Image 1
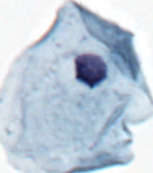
Cervical cytology, Papanicolaou stain.
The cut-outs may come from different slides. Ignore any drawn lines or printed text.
Read as intermediate squamous cell(s).
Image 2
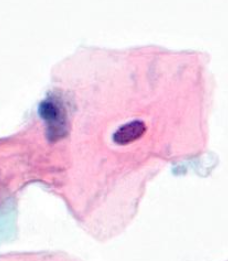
Read as squamous cell(s) with a perinuclear halo.
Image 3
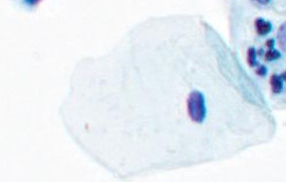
Interpretation: intermediate squamous cell(s).
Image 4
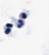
The finding here is polymorphonuclear neutrophil(s).
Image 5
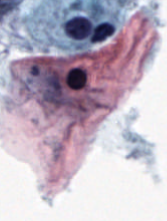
Read as superficial squamous cell(s).
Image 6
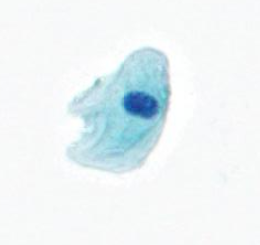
Intermediate squamous cell(s). Category: normal cellular component.